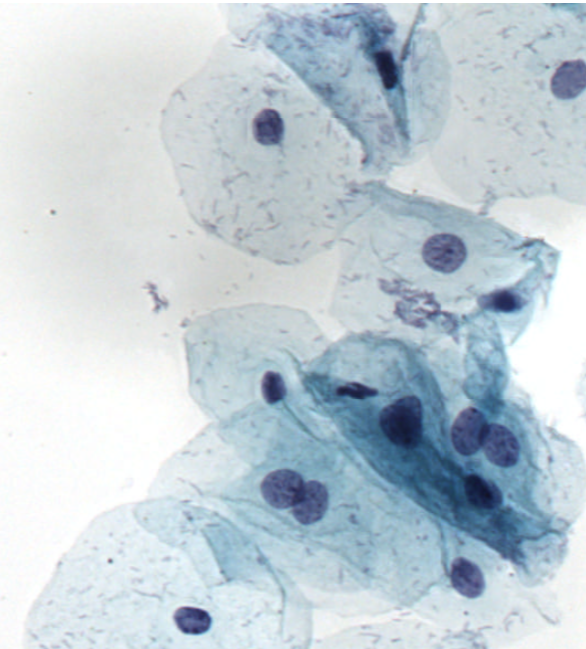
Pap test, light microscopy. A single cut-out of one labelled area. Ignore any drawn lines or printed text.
Interpretation: intermediate squamous cell(s).